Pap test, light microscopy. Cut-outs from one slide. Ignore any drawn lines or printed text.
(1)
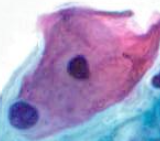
This shows superficial squamous cell(s).
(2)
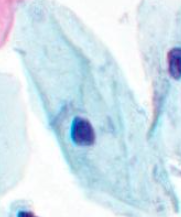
Interpretation: superficial squamous cell(s).
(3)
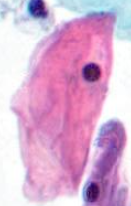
Read as superficial squamous cell(s).
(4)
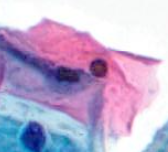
The finding here is superficial squamous cell(s).
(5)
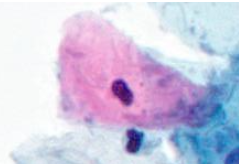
Interpretation: superficial squamous cell(s).
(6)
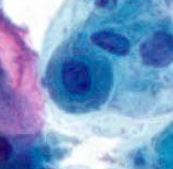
Seen here: squamous metaplasia (category: non-neoplastic finding).